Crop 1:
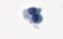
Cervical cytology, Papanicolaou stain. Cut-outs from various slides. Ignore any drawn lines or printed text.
Finding: endocervical cell(s)
Category: normal cellular component
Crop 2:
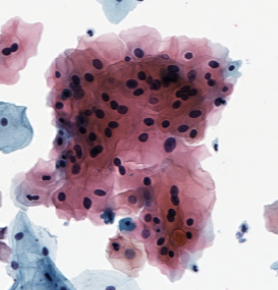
Finding: ASC-US
Category: epithelial cell abnormality, squamous
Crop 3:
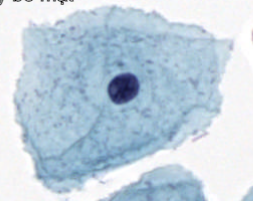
Finding: intermediate squamous cell(s)
Category: normal cellular component